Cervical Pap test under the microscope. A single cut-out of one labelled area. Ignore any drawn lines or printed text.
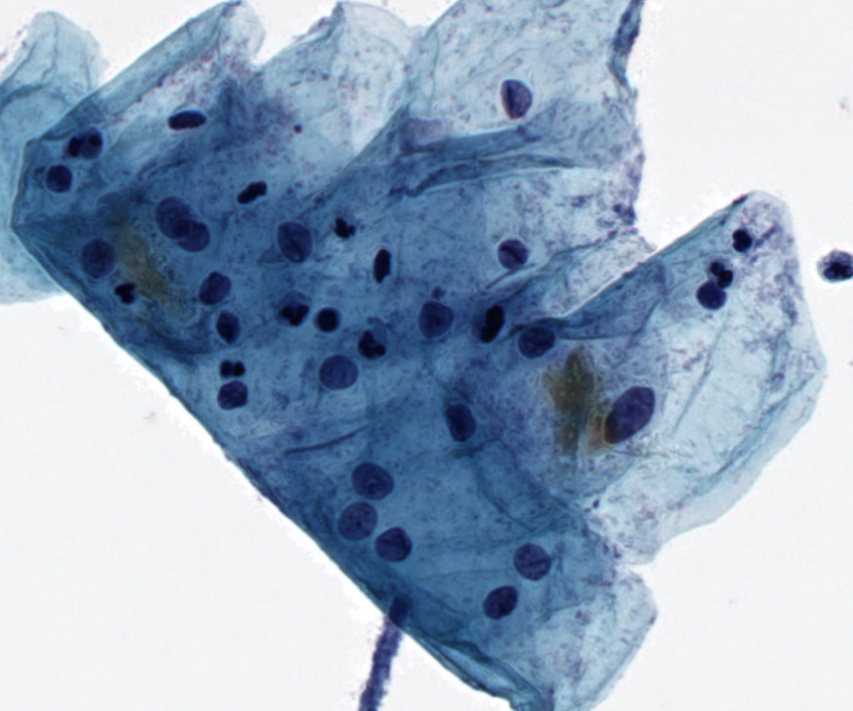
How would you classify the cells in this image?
Intermediate squamous cell(s).